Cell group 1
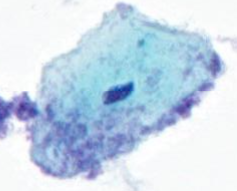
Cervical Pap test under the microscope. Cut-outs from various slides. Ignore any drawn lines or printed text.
The finding here is superficial squamous cell(s).
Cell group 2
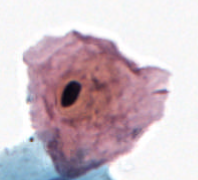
The finding here is superficial squamous cell(s).
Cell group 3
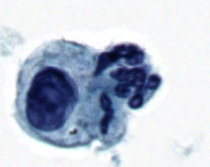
This shows low-grade squamous intraepithelial lesion (LSIL).
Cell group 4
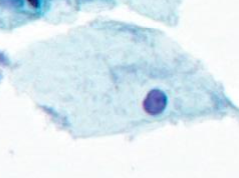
Seen here: intermediate squamous cell(s) (category: normal cellular component).
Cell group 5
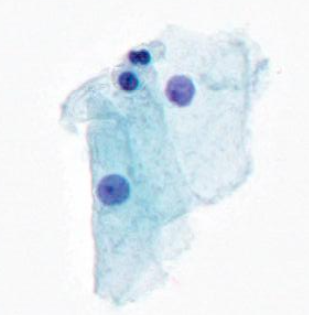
The finding here is intermediate squamous cell(s).
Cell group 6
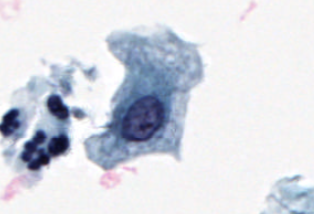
Interpretation: squamous cell(s) with repair.
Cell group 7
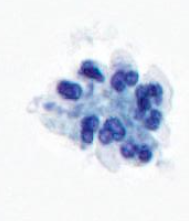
Neutrophil(s).
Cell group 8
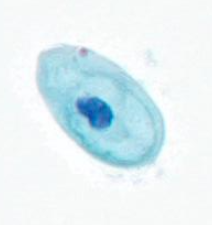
Squamous metaplasia.